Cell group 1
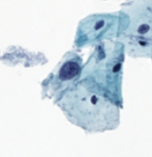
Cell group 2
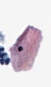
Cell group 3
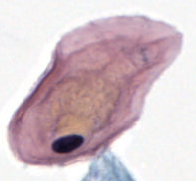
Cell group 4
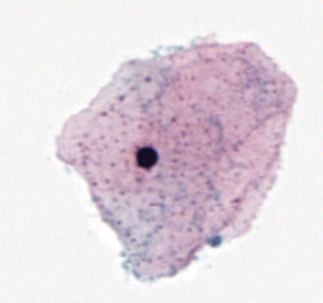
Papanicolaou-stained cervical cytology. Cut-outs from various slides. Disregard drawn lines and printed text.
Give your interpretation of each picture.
Cell group 1: low-grade squamous intraepithelial lesion (LSIL)
Cell group 2: superficial squamous cell(s)
Cell group 3: superficial squamous cell(s)
Cell group 4: superficial squamous cell(s)